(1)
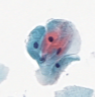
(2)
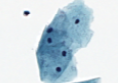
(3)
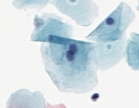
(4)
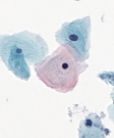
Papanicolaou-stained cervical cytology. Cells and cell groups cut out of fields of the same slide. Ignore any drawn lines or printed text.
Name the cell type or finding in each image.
Image 1: superficial squamous cell(s)
Image 2: superficial squamous cell(s)
Image 3: intermediate squamous cell(s)
Image 4: superficial squamous cell(s)